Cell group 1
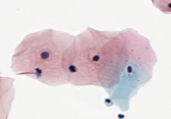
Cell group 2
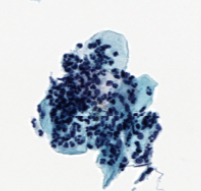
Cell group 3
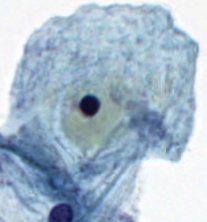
Cervical Pap test under the microscope.
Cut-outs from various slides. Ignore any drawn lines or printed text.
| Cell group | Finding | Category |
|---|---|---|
| 1 | superficial squamous cell(s) | normal cellular component |
| 2 | neutrophil(s) | - |
| 3 | superficial squamous cell(s) | normal cellular component |